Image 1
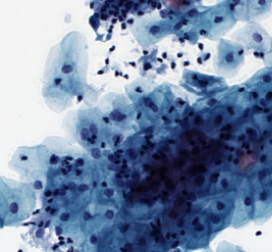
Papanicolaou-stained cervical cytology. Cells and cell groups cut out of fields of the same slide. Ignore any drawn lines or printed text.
Read as intermediate squamous cell(s).
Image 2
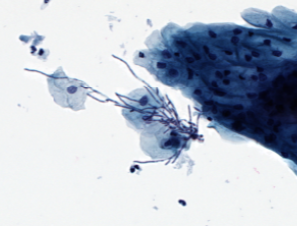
This shows fungal organisms morphologically consistent with Candida spp.
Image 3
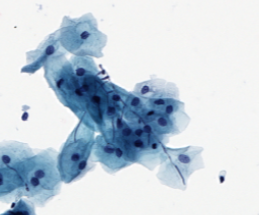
This shows fungal organisms morphologically consistent with Candida spp.
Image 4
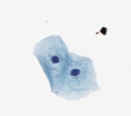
Interpretation: intermediate squamous cell(s).
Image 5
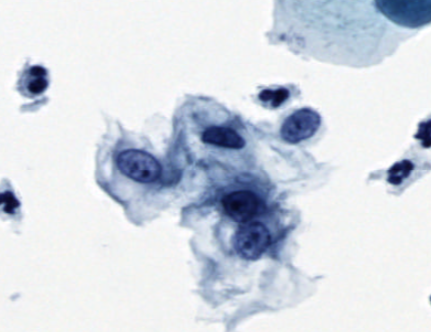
Interpretation: intermediate squamous cell(s).